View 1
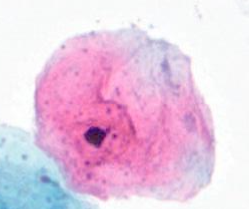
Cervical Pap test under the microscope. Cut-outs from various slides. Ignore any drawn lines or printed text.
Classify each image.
This shows superficial squamous cell(s).
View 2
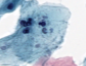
Gardnerella vaginalis.